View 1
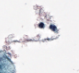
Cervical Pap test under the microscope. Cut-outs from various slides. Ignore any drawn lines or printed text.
{"finding": "Candida spp.", "category": "organism"}
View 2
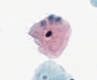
{"finding": "superficial squamous cell(s)", "category": "normal cellular component"}